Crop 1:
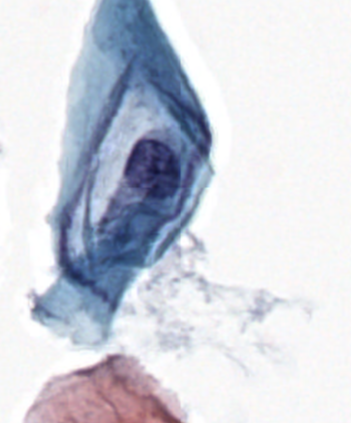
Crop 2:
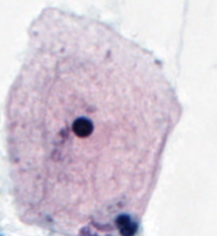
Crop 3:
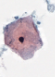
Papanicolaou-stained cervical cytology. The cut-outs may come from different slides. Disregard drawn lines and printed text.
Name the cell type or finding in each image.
Crop 1: LSIL
Crop 2: superficial squamous cell(s)
Crop 3: superficial squamous cell(s)